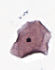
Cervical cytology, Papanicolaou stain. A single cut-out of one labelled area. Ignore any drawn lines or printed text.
Seen here: superficial squamous cell(s) (category: normal cellular component).